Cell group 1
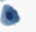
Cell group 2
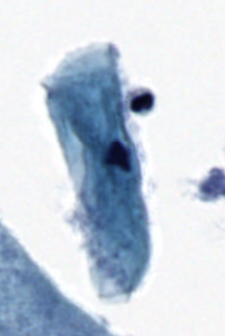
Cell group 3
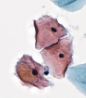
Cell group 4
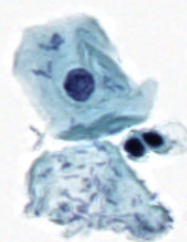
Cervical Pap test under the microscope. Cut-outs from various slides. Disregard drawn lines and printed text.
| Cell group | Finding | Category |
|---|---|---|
| 1 | squamous metaplasia | non-neoplastic finding |
| 2 | superficial squamous cell(s) | normal cellular component |
| 3 | superficial squamous cell(s) | normal cellular component |
| 4 | intermediate squamous cell(s) | normal cellular component |